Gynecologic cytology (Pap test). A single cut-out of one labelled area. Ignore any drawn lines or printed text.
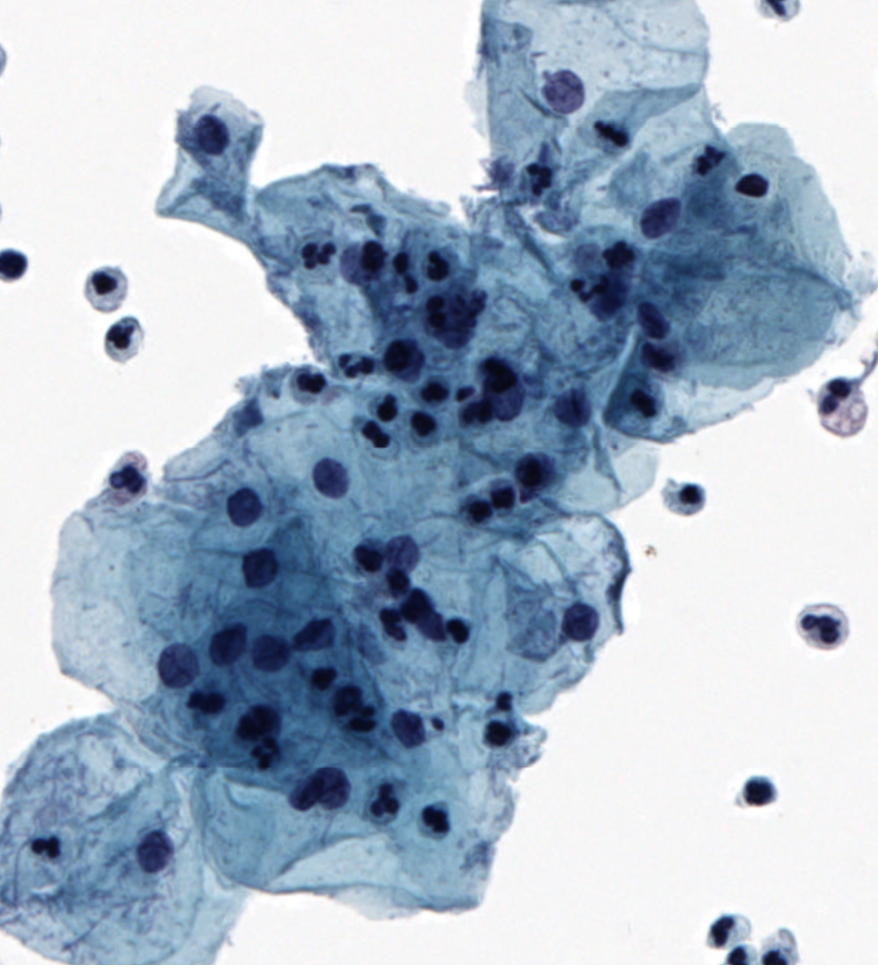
Intermediate squamous cell(s).